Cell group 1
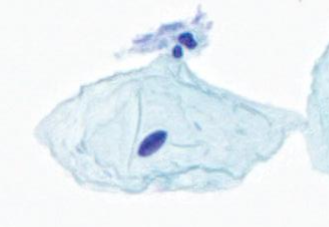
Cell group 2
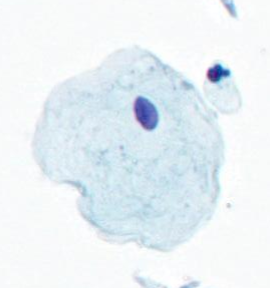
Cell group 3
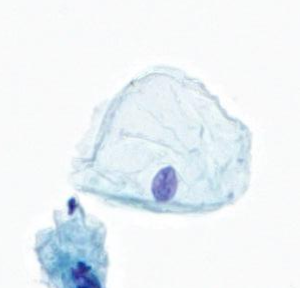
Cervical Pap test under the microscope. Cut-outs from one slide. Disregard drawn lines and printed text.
Cell group 1: superficial squamous cell(s)
Cell group 2: intermediate squamous cell(s)
Cell group 3: intermediate squamous cell(s)